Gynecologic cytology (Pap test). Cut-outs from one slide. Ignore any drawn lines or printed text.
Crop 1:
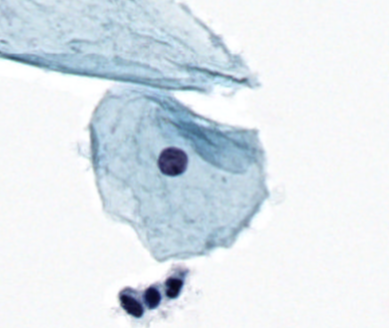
{"finding": "intermediate squamous cell(s)", "category": "normal cellular component"}
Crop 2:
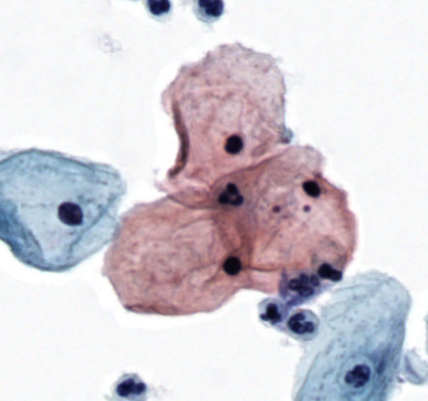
{"finding": "superficial squamous cell(s)", "category": "normal cellular component"}
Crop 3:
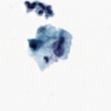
{"finding": "LSIL", "category": "epithelial cell abnormality, squamous"}
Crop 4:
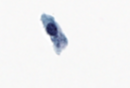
{"finding": "LSIL", "category": "epithelial cell abnormality, squamous"}
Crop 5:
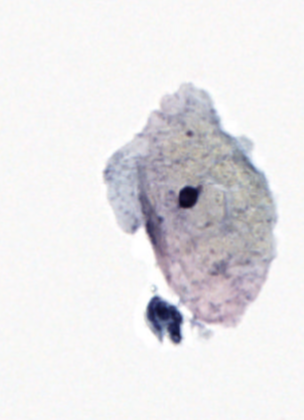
{"finding": "superficial squamous cell(s)", "category": "normal cellular component"}
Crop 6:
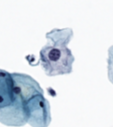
{"finding": "LSIL", "category": "epithelial cell abnormality, squamous"}
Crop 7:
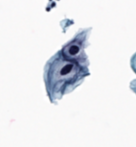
{"finding": "LSIL", "category": "epithelial cell abnormality, squamous"}
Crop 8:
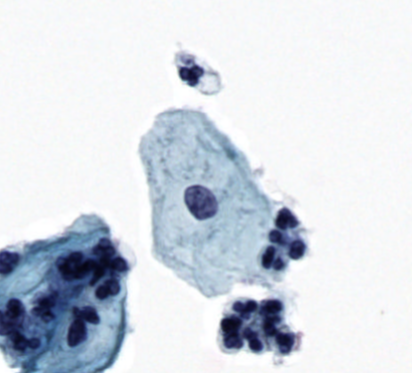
{"finding": "intermediate squamous cell(s)", "category": "normal cellular component"}